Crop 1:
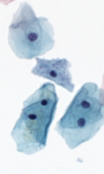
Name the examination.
Pap test, light microscopy.
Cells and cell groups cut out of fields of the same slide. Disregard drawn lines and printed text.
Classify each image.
Read as intermediate squamous cell(s).
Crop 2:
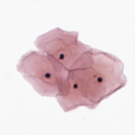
Seen here: superficial squamous cell(s) (category: normal cellular component).
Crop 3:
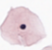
Seen here: superficial squamous cell(s) (category: normal cellular component).
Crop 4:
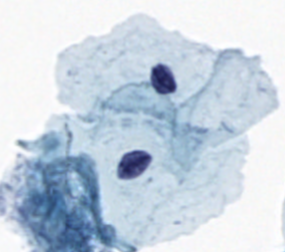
Read as intermediate squamous cell(s).
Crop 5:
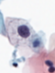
The finding here is LSIL.
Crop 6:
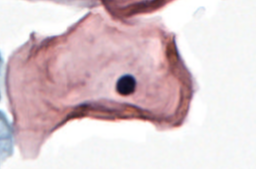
Superficial squamous cell(s). Category: normal cellular component.